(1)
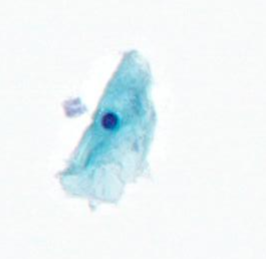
Cervical Pap test under the microscope.
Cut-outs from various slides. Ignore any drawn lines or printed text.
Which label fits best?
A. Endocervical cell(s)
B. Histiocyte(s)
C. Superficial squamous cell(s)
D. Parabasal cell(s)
C. Superficial squamous cell(s)
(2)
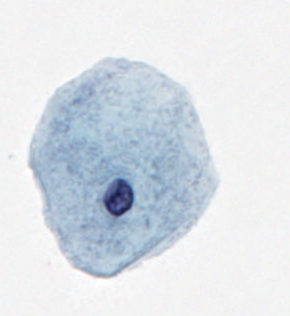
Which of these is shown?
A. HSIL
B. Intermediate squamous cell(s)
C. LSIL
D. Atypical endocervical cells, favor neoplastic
B. Intermediate squamous cell(s)